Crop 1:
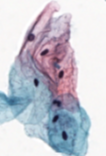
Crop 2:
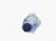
Cervical Pap test under the microscope.
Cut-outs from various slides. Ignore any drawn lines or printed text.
Crop 1: superficial squamous cell(s)
Crop 2: endocervical cell(s)